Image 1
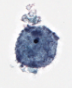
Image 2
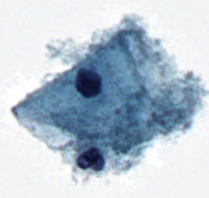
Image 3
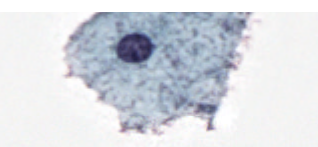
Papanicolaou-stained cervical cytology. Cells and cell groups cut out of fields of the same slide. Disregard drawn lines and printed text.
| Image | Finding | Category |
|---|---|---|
| 1 | shift in flora suggestive of bacterial vaginosis | organism |
| 2 | superficial squamous cell(s) | normal cellular component |
| 3 | intermediate squamous cell(s) | normal cellular component |